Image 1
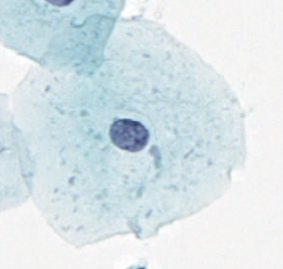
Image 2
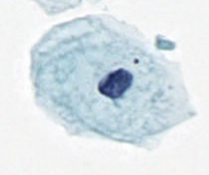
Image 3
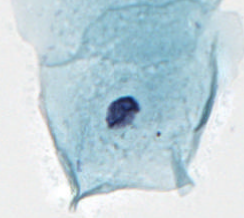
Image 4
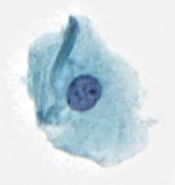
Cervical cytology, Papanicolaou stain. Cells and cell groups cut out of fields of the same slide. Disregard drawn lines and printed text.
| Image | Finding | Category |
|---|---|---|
| 1 | intermediate squamous cell(s) | normal cellular component |
| 2 | intermediate squamous cell(s) | normal cellular component |
| 3 | intermediate squamous cell(s) | normal cellular component |
| 4 | intermediate squamous cell(s) | normal cellular component |